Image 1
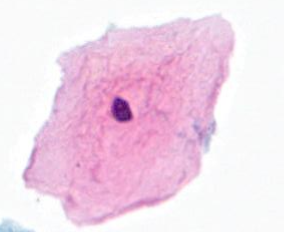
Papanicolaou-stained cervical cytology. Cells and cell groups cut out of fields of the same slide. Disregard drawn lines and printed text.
Interpretation: superficial squamous cell(s).
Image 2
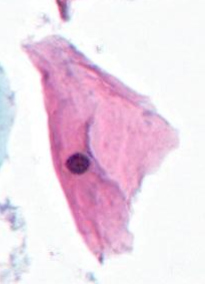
Read as superficial squamous cell(s).
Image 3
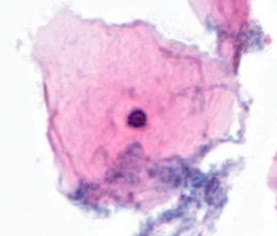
This shows superficial squamous cell(s).
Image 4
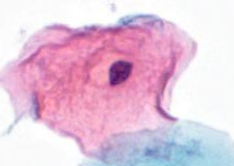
Seen here: superficial squamous cell(s) (category: normal cellular component).